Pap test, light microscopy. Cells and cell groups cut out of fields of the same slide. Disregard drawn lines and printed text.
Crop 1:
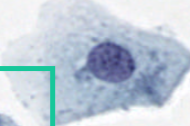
{"finding": "intermediate squamous cell(s)", "category": "normal cellular component"}
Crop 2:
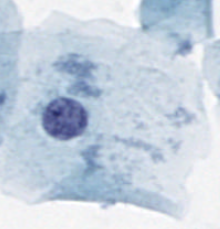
{"finding": "intermediate squamous cell(s)", "category": "normal cellular component"}
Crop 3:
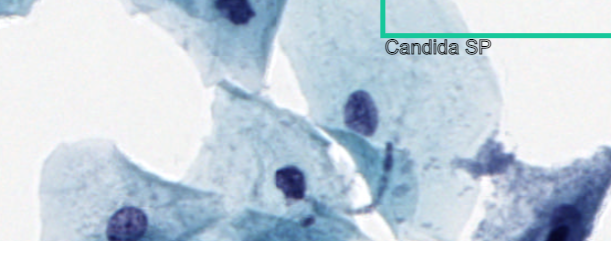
{"finding": "Candida spp.", "category": "organism"}
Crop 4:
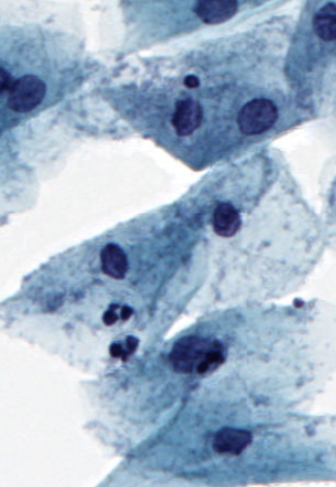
{"finding": "intermediate squamous cell(s)", "category": "normal cellular component"}
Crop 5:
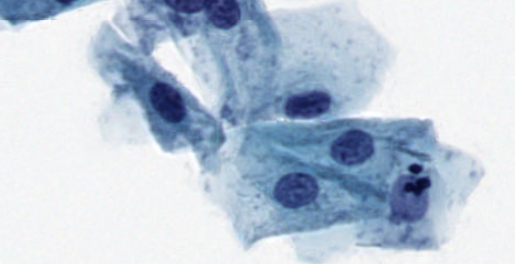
{"finding": "intermediate squamous cell(s)", "category": "normal cellular component"}